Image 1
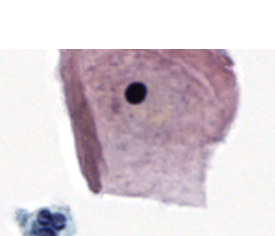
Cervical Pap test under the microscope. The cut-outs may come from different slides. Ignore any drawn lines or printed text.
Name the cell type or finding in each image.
Superficial squamous cell(s).
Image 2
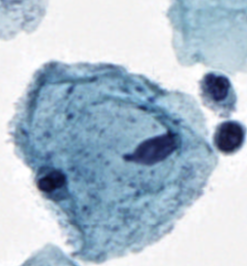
The finding here is intermediate squamous cell(s).
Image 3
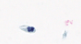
Polymorphonuclear neutrophil(s).
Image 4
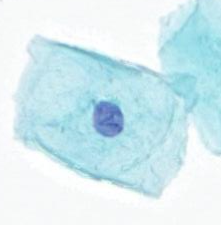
Interpretation: intermediate squamous cell(s).
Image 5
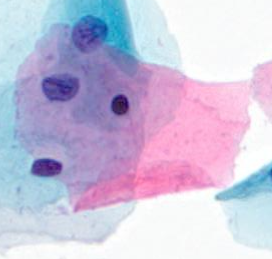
Seen here: superficial squamous cell(s) (category: normal cellular component).
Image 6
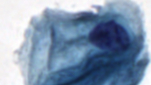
Read as intermediate squamous cell(s).